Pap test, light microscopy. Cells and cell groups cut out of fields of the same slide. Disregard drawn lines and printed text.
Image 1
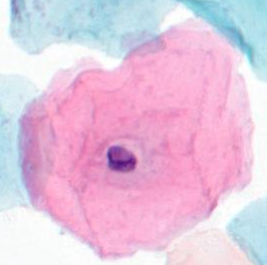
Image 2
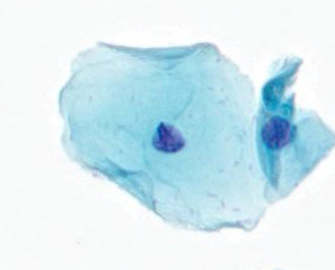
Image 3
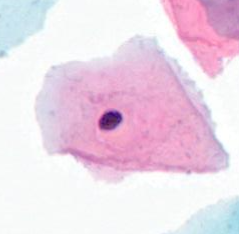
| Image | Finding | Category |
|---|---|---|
| 1 | superficial squamous cell(s) | normal cellular component |
| 2 | intermediate squamous cell(s) | normal cellular component |
| 3 | superficial squamous cell(s) | normal cellular component |